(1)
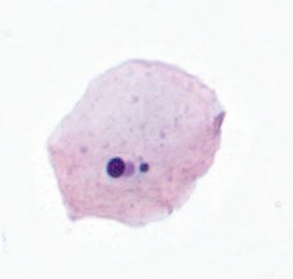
Gynecologic cytology (Pap test).
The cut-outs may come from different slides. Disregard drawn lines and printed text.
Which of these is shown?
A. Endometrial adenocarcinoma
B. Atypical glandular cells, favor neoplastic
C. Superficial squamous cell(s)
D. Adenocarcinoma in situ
C. Superficial squamous cell(s)
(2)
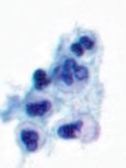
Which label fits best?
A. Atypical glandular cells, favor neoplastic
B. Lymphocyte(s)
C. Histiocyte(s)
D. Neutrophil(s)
D. Neutrophil(s)